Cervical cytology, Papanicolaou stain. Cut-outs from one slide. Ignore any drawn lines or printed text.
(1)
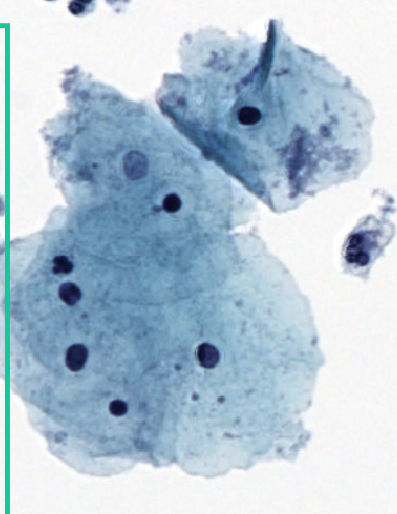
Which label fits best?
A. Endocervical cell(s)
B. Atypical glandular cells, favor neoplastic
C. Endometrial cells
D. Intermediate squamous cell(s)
D. Intermediate squamous cell(s)
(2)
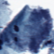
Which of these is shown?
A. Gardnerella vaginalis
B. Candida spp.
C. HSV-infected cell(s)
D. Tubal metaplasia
A. Gardnerella vaginalis
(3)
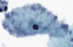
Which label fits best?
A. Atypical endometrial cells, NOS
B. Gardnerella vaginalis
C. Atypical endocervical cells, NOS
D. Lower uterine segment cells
B. Gardnerella vaginalis